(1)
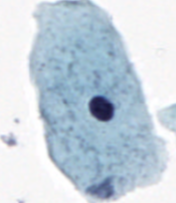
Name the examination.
Papanicolaou-stained cervical cytology.
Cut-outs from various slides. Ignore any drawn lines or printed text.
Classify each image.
This shows superficial squamous cell(s).
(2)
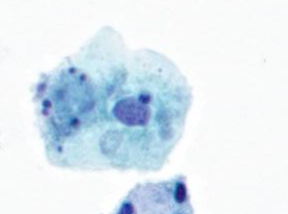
Read as Trichomonas vaginalis.
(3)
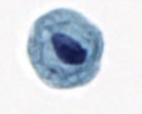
Read as parabasal cell(s).
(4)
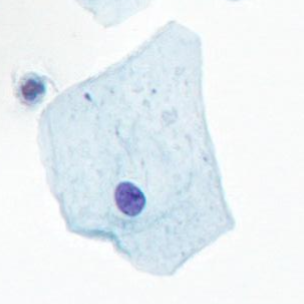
Intermediate squamous cell(s). Category: normal cellular component.
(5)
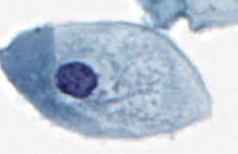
Intermediate squamous cell(s).
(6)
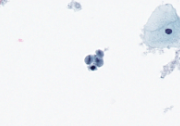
This shows Trichomonas vaginalis.
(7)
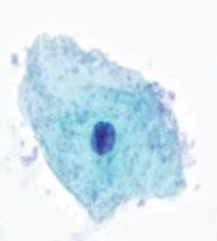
Intermediate squamous cell(s).
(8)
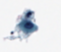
This shows squamous metaplasia.